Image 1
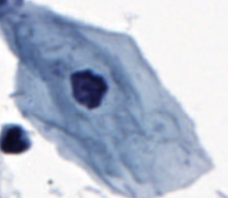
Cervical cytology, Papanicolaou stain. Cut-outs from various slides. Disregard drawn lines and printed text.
Finding: superficial squamous cell(s)
Category: normal cellular component
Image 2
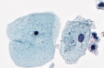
Finding: intermediate squamous cell(s)
Category: normal cellular component
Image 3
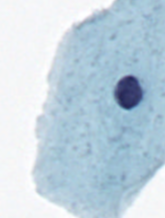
Finding: intermediate squamous cell(s)
Category: normal cellular component